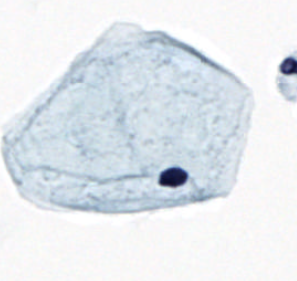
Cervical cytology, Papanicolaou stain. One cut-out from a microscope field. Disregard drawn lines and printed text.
This shows superficial squamous cell(s).